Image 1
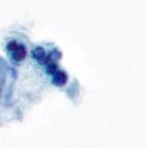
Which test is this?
Pap test, light microscopy.
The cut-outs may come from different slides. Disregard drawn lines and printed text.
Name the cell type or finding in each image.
Interpretation: polymorphonuclear neutrophil(s).
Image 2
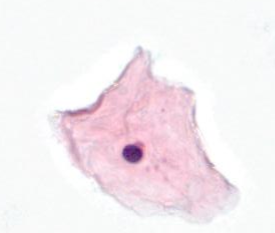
Superficial squamous cell(s). Category: normal cellular component.
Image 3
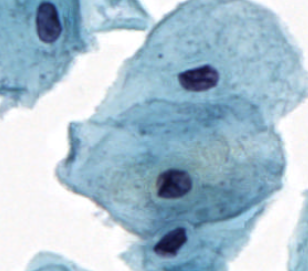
The finding here is intermediate squamous cell(s).
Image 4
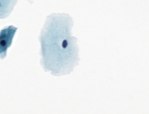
Superficial squamous cell(s).
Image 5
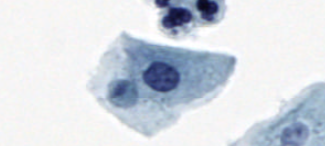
Read as intermediate squamous cell(s).